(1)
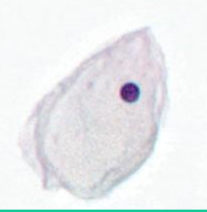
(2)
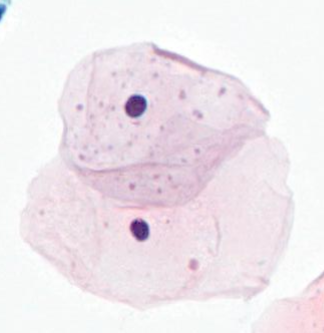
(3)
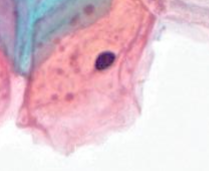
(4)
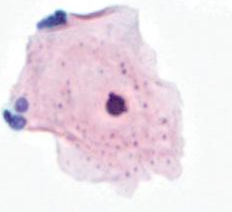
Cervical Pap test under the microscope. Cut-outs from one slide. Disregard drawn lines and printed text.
Image 1: superficial squamous cell(s)
Image 2: superficial squamous cell(s)
Image 3: superficial squamous cell(s)
Image 4: superficial squamous cell(s)